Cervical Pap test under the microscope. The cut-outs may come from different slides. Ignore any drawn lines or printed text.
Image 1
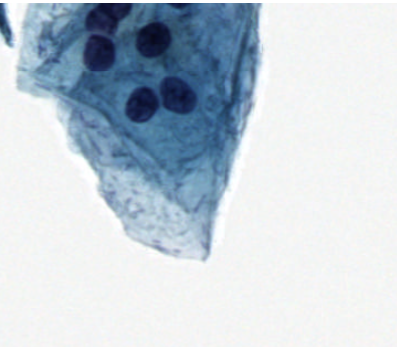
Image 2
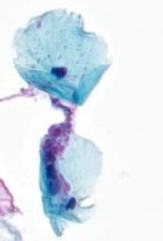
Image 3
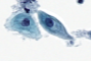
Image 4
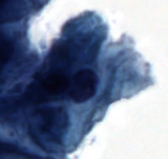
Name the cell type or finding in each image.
Image 1: intermediate squamous cell(s)
Image 2: superficial squamous cell(s)
Image 3: squamous metaplasia
Image 4: intermediate squamous cell(s)